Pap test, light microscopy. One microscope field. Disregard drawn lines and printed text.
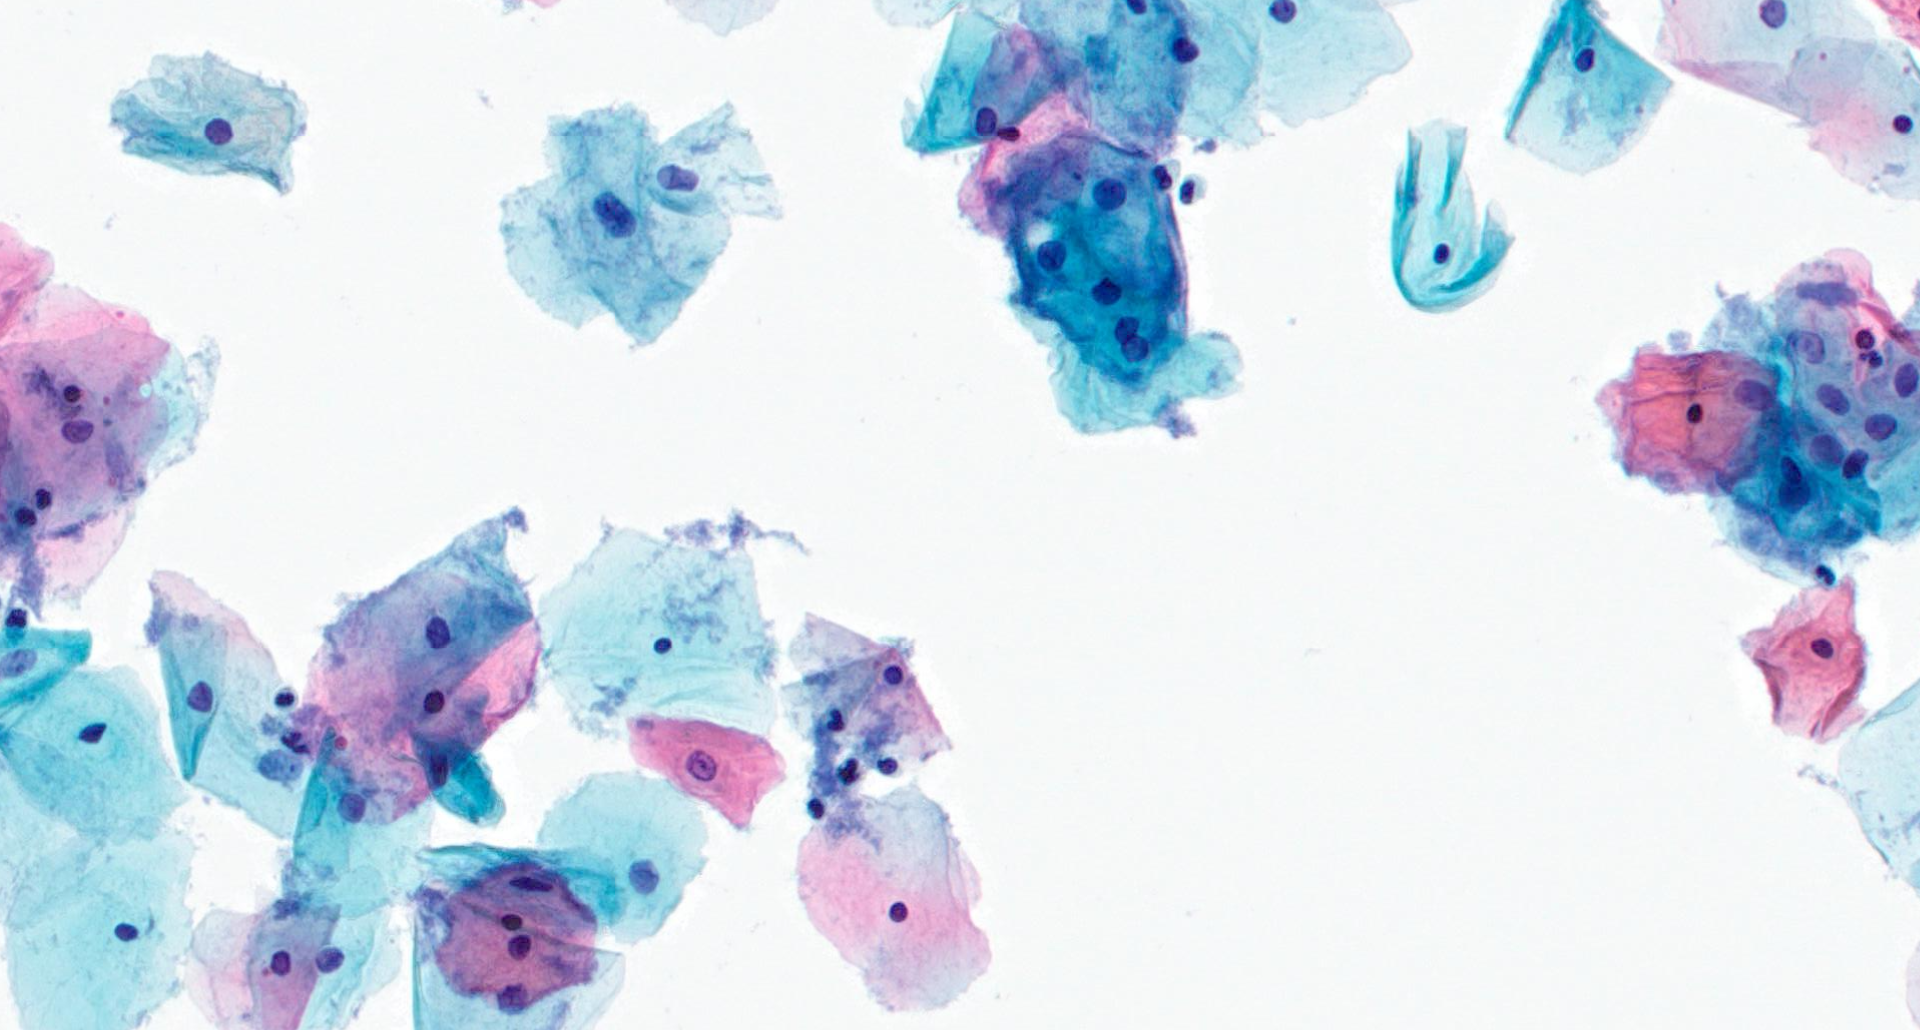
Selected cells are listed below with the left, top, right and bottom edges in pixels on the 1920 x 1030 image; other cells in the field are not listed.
- left=2, top=638, right=250, bottom=864: superficial squamous cell(s)
- left=79, top=24, right=386, bottom=291: intermediate squamous cell(s)
- left=762, top=769, right=1069, bottom=1030: superficial squamous cell(s)
- left=902, top=42, right=1272, bottom=507: intermediate squamous cell(s)
- left=1351, top=90, right=1545, bottom=345: superficial squamous cell(s)
- left=1469, top=0, right=1667, bottom=189: superficial squamous cell(s)